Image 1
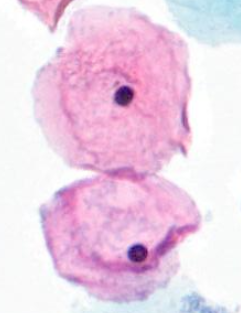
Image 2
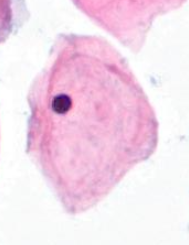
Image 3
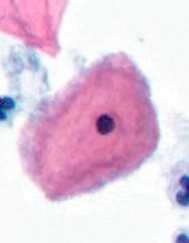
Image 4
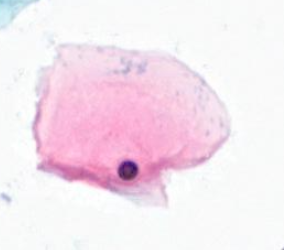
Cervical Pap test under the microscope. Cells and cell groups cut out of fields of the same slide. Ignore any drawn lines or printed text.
{"image_1": "superficial squamous cell(s)", "image_2": "superficial squamous cell(s)", "image_3": "superficial squamous cell(s)", "image_4": "superficial squamous cell(s)"}